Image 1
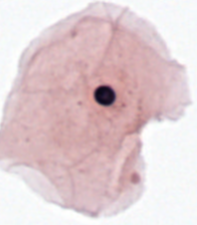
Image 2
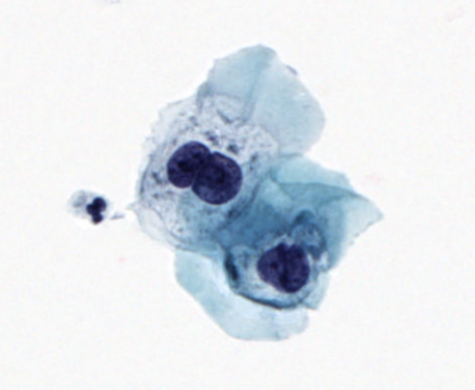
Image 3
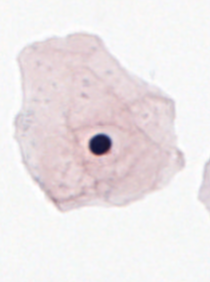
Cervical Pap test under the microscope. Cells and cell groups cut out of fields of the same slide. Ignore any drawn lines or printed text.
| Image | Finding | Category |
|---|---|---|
| 1 | superficial squamous cell(s) | normal cellular component |
| 2 | low-grade squamous intraepithelial lesion (LSIL) | epithelial cell abnormality, squamous |
| 3 | superficial squamous cell(s) | normal cellular component |